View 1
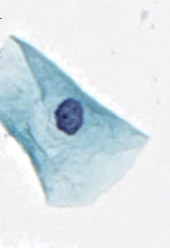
Papanicolaou-stained cervical cytology.
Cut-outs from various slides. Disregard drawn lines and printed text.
Intermediate squamous cell(s). Category: normal cellular component.
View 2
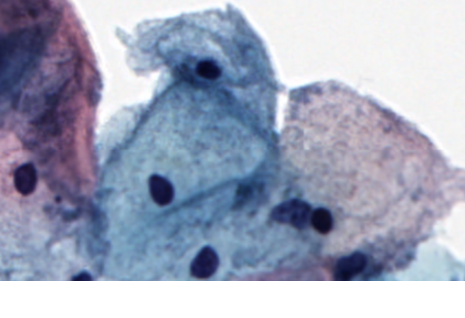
Gardnerella vaginalis.
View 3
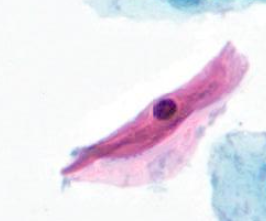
Read as superficial squamous cell(s).
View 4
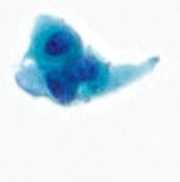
Squamous metaplasia. Category: non-neoplastic finding.
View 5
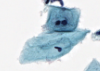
Interpretation: superficial squamous cell(s).
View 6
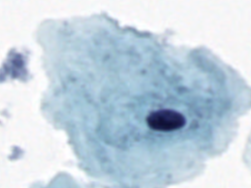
Superficial squamous cell(s).
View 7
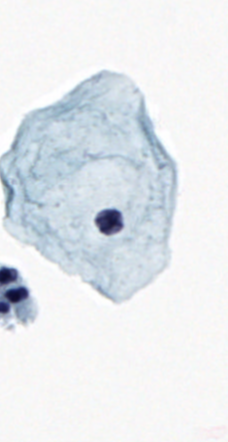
Intermediate squamous cell(s). Category: normal cellular component.
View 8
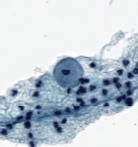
This shows squamous metaplasia.